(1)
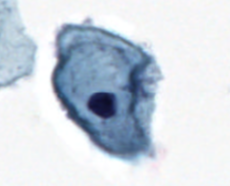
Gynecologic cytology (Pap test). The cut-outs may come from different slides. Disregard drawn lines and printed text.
Intermediate squamous cell(s).
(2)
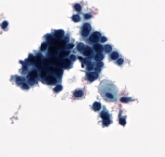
This shows atypical squamous cells, cannot exclude HSIL (ASC-H).
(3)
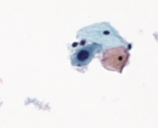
LSIL.
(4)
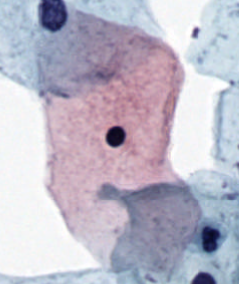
Seen here: superficial squamous cell(s) (category: normal cellular component).
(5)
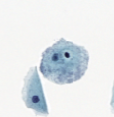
The finding here is superficial squamous cell(s).
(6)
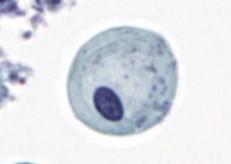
Interpretation: parabasal cell(s).
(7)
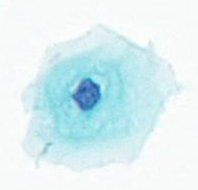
Intermediate squamous cell(s). Category: normal cellular component.
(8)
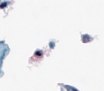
Read as Trichomonas vaginalis.